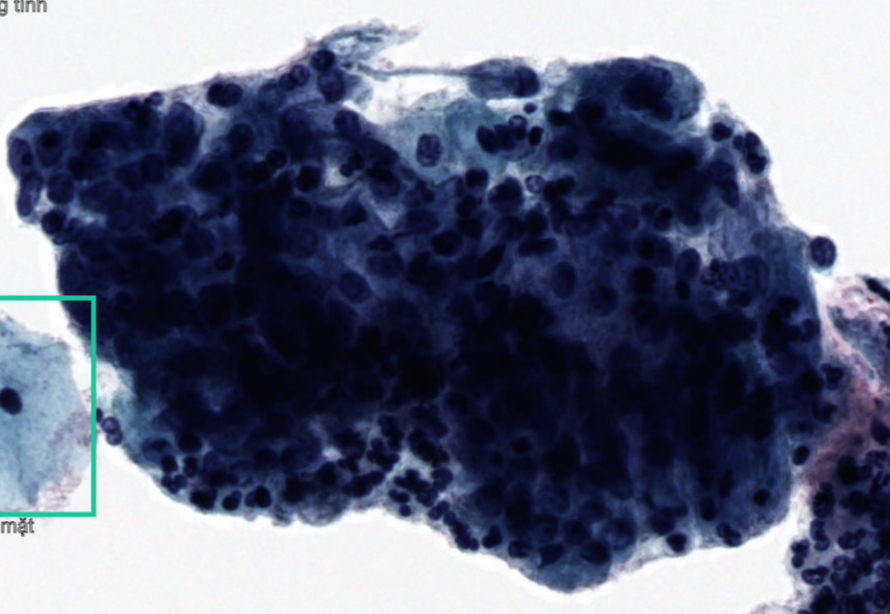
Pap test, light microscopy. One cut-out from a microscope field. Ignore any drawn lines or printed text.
The finding here is endocervical cell(s).